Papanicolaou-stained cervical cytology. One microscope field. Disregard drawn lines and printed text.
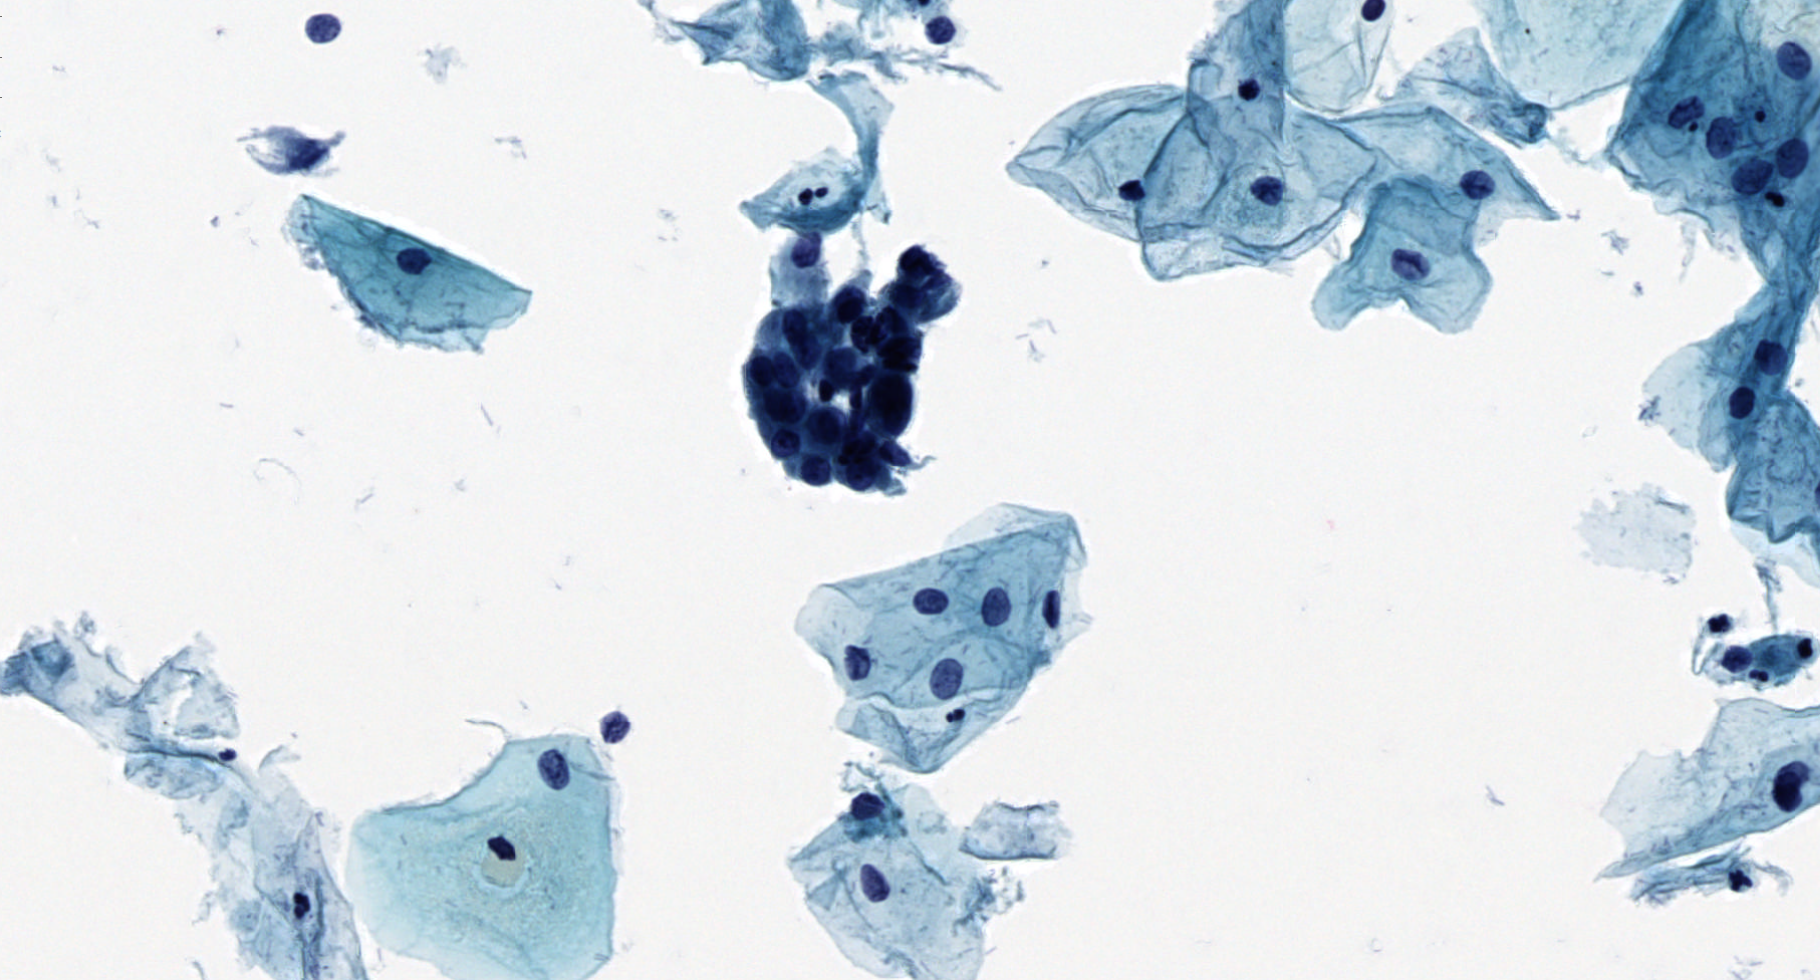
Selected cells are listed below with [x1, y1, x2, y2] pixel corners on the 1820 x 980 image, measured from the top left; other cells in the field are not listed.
Intermediate squamous cell(s) at [233, 181, 587, 395]
Lymphocyte(s) at [279, 3, 382, 52]
Lymphocyte(s) at [588, 703, 652, 753]
Atypical endocervical cells, not otherwise specified at [725, 245, 980, 539]
Intermediate squamous cell(s) at [770, 511, 1142, 787]
Squamous cell(s) with repair at [814, 532, 1086, 776]
Intermediate squamous cell(s) at [1001, 0, 1571, 372]
Intermediate squamous cell(s) at [1301, 172, 1498, 349]
Intermediate squamous cell(s) at [1604, 0, 1820, 604]